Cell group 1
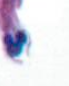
Cervical cytology, Papanicolaou stain.
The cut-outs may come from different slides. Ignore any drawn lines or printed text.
This shows neutrophil(s).
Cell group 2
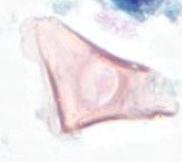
Keratotic change. Category: non-neoplastic finding.
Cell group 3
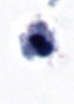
Neutrophil(s).